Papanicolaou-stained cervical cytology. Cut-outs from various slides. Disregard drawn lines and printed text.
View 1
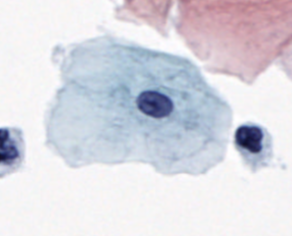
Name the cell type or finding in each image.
Read as intermediate squamous cell(s).
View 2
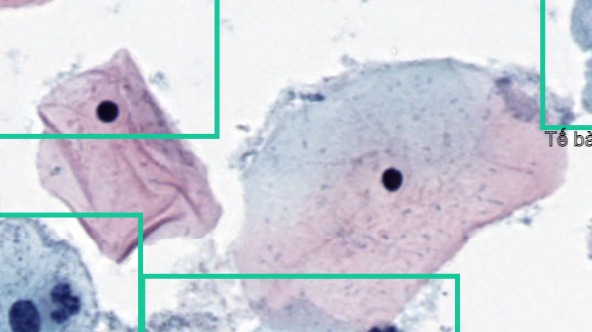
This shows superficial squamous cell(s).
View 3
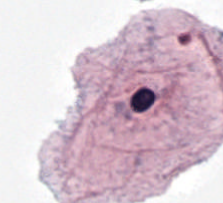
Superficial squamous cell(s). Category: normal cellular component.
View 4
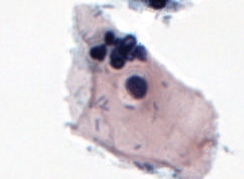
The finding here is superficial squamous cell(s).
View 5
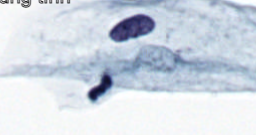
Intermediate squamous cell(s).